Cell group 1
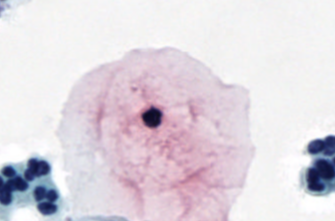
Pap test, light microscopy.
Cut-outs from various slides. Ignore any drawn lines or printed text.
This shows superficial squamous cell(s).
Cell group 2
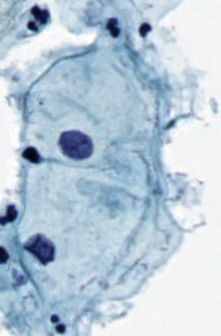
Intermediate squamous cell(s).
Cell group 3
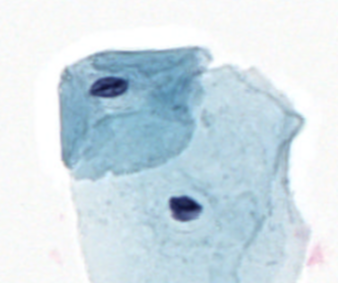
Interpretation: intermediate squamous cell(s).
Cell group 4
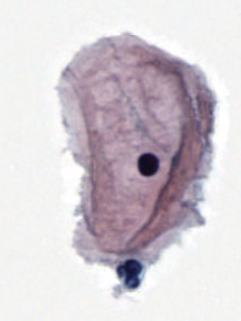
Read as superficial squamous cell(s).
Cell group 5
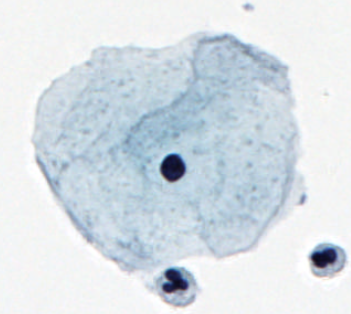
This shows superficial squamous cell(s).
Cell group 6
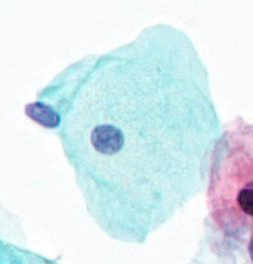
This shows intermediate squamous cell(s).